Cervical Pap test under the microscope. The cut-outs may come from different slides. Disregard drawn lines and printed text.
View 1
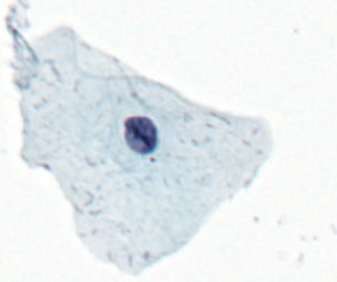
Seen here: intermediate squamous cell(s) (category: normal cellular component).
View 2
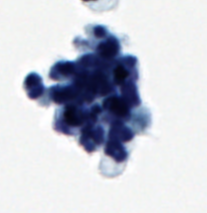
Interpretation: polymorphonuclear neutrophil(s).